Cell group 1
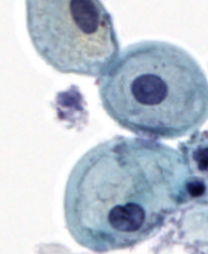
Cervical cytology, Papanicolaou stain.
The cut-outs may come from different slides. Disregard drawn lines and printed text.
Seen here: parabasal cell(s) (category: normal cellular component).
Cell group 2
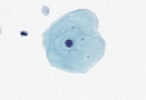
Superficial squamous cell(s). Category: normal cellular component.
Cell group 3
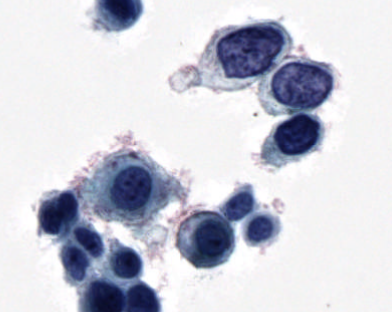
Seen here: HSIL (category: epithelial cell abnormality, squamous).
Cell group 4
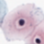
Read as squamous cell(s) with a perinuclear halo.
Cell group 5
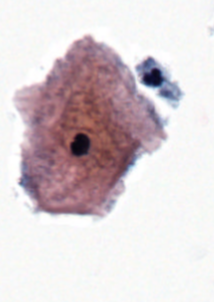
Interpretation: superficial squamous cell(s).
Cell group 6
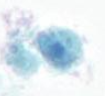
Trichomonas vaginalis. Category: organism.
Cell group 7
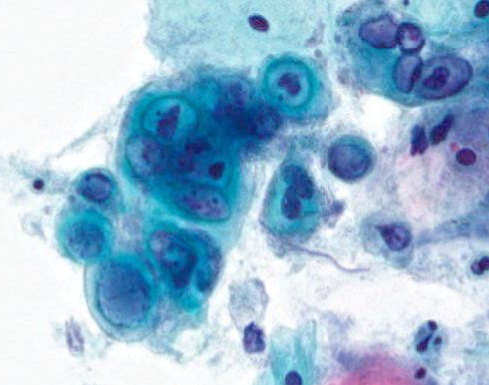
Cell(s) infected with herpes simplex virus (HSV).
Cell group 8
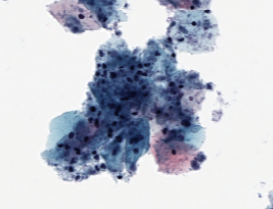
Seen here: Gardnerella vaginalis (shift in flora suggestive of bacterial vaginosis) (category: organism).